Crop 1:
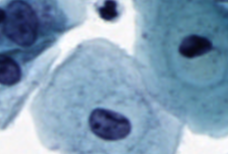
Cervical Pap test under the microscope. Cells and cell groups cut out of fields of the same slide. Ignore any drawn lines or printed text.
Read as intermediate squamous cell(s).
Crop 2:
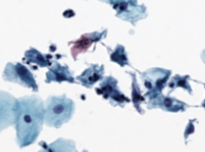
Seen here: Candida spp. (category: organism).
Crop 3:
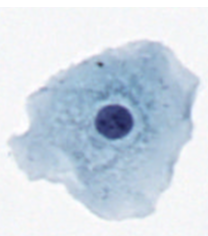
Intermediate squamous cell(s). Category: normal cellular component.
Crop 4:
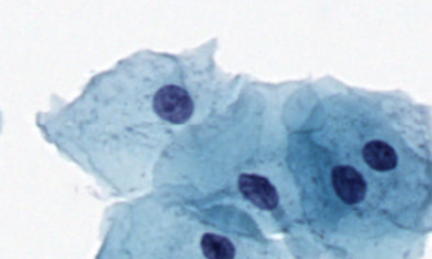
The finding here is intermediate squamous cell(s).
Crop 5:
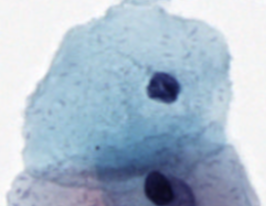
Seen here: superficial squamous cell(s) (category: normal cellular component).
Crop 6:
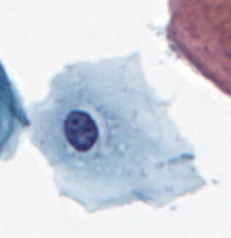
Read as intermediate squamous cell(s).